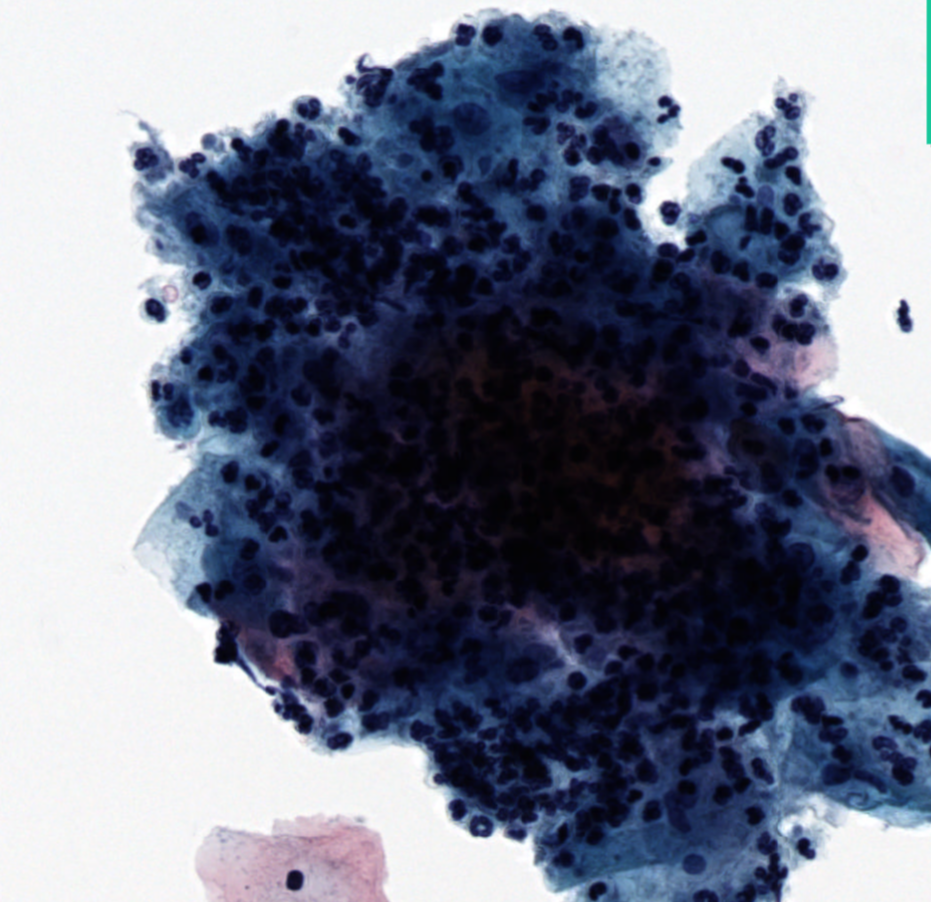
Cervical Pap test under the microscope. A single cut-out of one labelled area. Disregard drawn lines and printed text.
Finding: neutrophil(s)